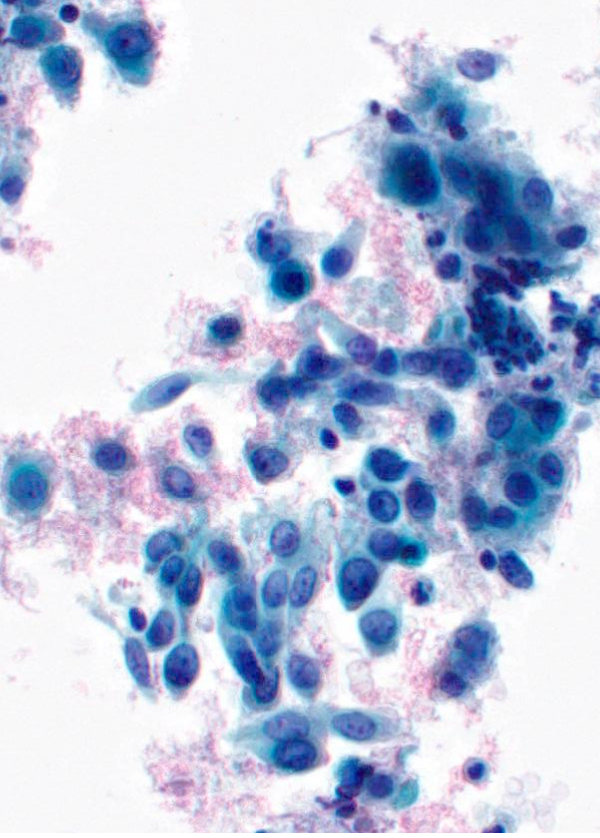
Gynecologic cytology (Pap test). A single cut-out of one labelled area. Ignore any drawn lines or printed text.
Interpretation: high-grade squamous intraepithelial lesion (HSIL).